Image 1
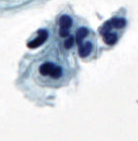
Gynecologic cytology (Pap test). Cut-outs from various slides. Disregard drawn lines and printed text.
Finding: neutrophil(s)
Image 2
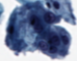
Finding: Gardnerella vaginalis (shift in flora suggestive of bacterial vaginosis)
Category: organism
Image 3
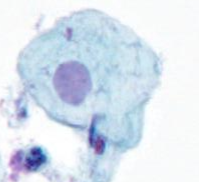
Finding: intermediate squamous cell(s)
Category: normal cellular component
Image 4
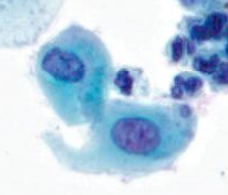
Finding: ASC-H
Category: epithelial cell abnormality, squamous